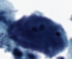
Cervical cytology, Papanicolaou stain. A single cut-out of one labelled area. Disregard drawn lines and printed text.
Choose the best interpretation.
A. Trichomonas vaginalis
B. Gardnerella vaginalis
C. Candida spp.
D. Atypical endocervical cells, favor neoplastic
B. Gardnerella vaginalis